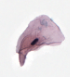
Cervical cytology, Papanicolaou stain.
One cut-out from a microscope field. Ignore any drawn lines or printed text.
Finding: superficial squamous cell(s)
Category: normal cellular component